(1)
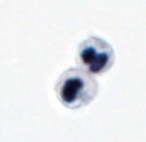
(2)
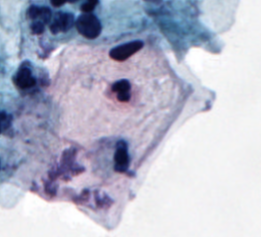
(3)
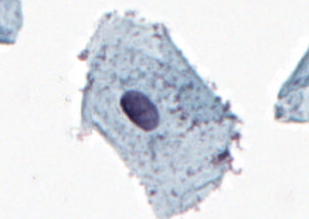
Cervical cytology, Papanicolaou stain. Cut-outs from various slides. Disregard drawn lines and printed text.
{"image_1": "neutrophil(s)", "image_2": "superficial squamous cell(s)", "image_3": "intermediate squamous cell(s)"}